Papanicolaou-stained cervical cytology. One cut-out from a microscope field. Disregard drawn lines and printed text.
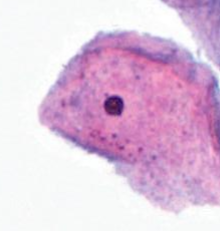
The finding here is superficial squamous cell(s).